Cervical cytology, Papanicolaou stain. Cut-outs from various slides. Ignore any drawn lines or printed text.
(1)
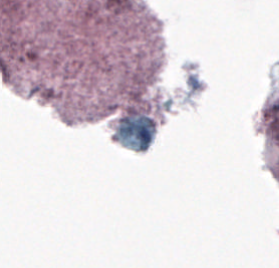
This shows Trichomonas vaginalis.
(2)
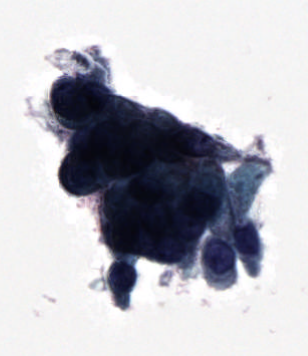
Interpretation: atypical glandular cells, not otherwise specified (AGC-NOS).
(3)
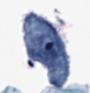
Read as Gardnerella vaginalis (shift in flora suggestive of bacterial vaginosis).
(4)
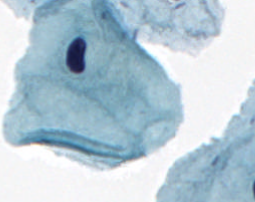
Read as superficial squamous cell(s).
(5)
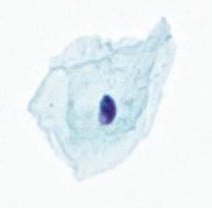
Read as intermediate squamous cell(s).
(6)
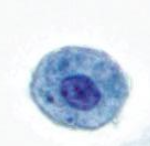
Parabasal cell(s).